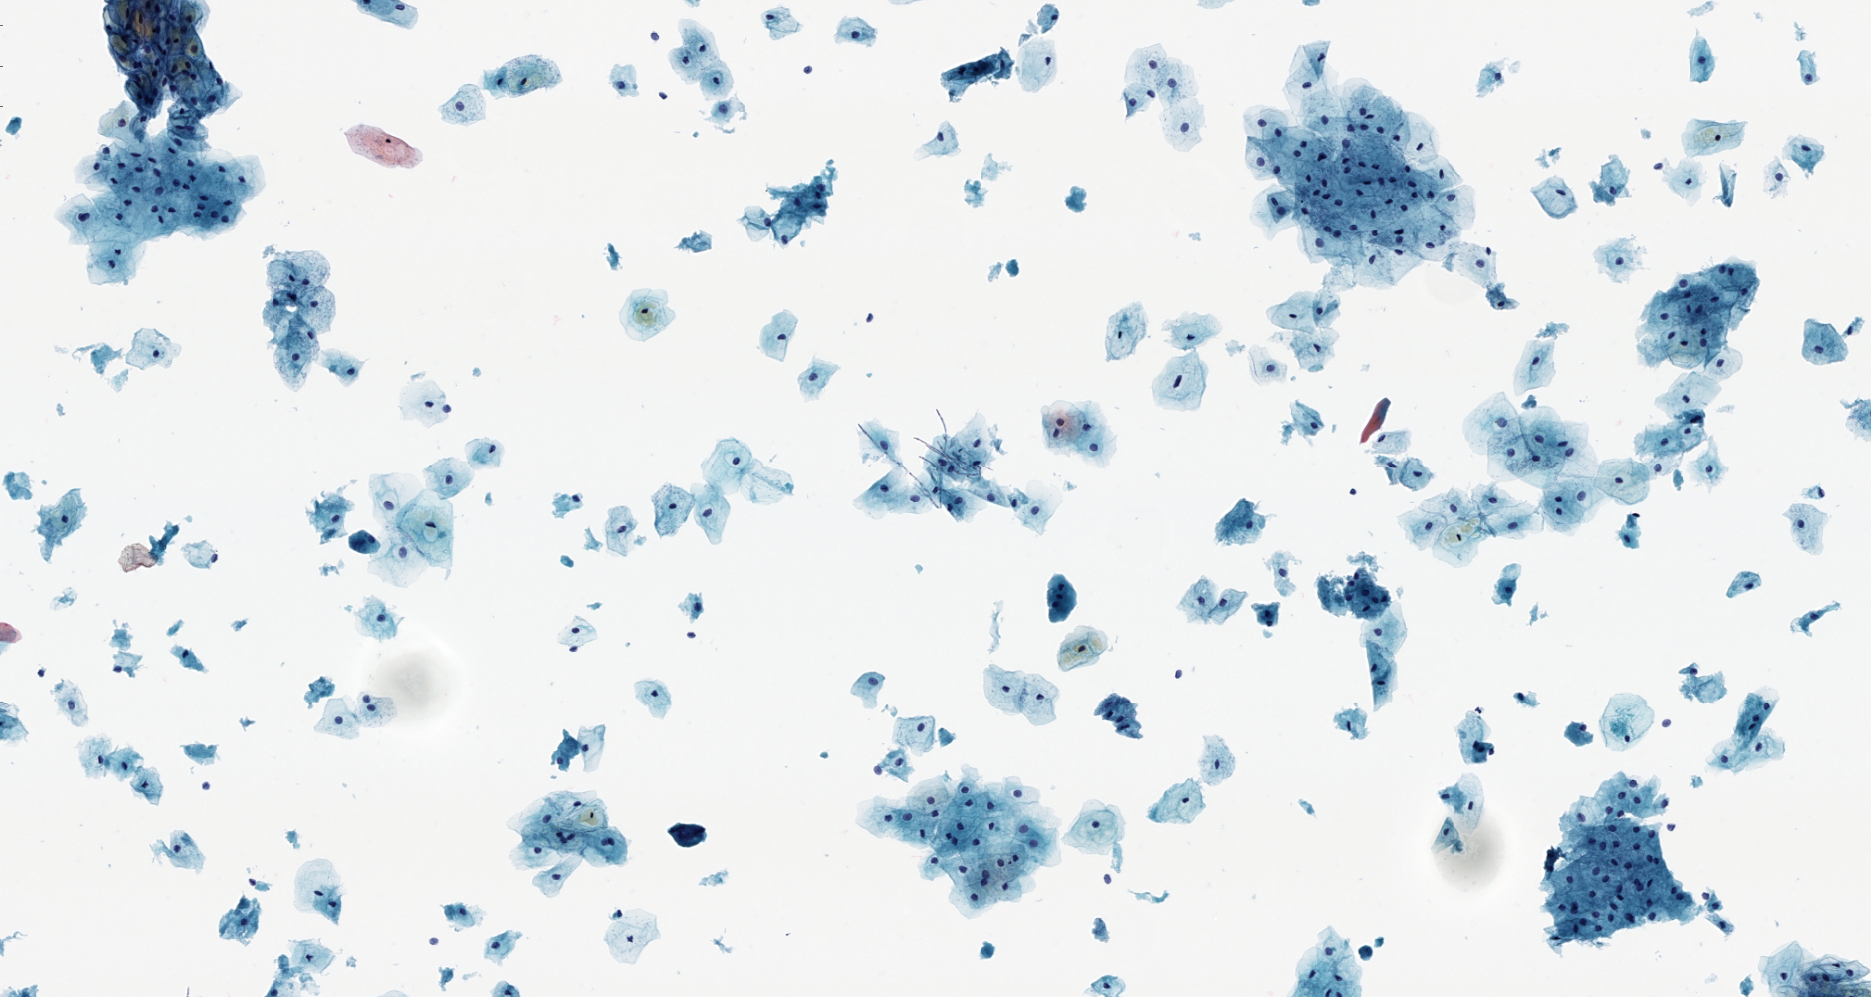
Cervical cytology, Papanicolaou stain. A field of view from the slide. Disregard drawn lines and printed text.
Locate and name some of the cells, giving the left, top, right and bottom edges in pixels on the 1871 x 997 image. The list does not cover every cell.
Superficial squamous cell(s) at left=330, top=102, right=442, bottom=190
Superficial squamous cell(s) at left=639, top=426, right=815, bottom=572
Fungal organisms morphologically consistent with Candida spp. at left=843, top=400, right=1047, bottom=542
Intermediate squamous cell(s) at left=1110, top=17, right=1225, bottom=170